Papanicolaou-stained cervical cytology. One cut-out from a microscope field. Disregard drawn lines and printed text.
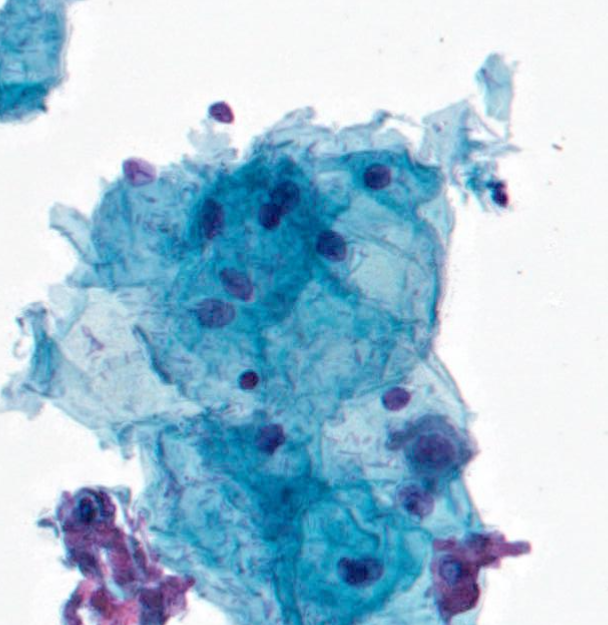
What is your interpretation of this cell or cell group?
This shows intermediate squamous cell(s).